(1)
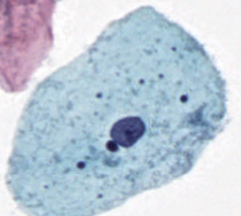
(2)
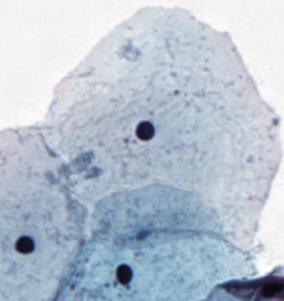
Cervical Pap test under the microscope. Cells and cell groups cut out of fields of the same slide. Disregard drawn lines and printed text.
Image 1: intermediate squamous cell(s)
Image 2: superficial squamous cell(s)